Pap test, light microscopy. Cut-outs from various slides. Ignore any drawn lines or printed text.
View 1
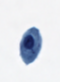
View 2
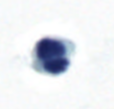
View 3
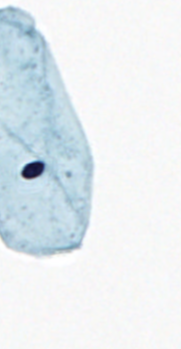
View 1: ASC-US
View 2: neutrophil(s)
View 3: superficial squamous cell(s)